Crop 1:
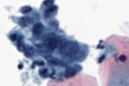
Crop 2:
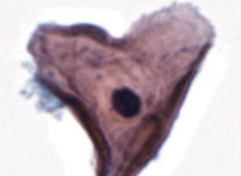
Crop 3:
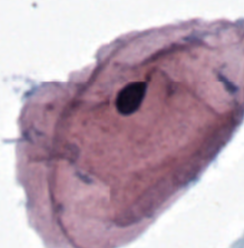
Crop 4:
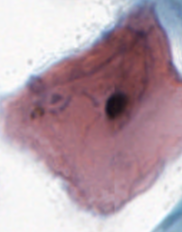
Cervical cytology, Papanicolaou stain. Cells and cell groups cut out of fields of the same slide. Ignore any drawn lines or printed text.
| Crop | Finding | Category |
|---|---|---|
| 1 | endocervical cell(s) | normal cellular component |
| 2 | superficial squamous cell(s) | normal cellular component |
| 3 | superficial squamous cell(s) | normal cellular component |
| 4 | superficial squamous cell(s) | normal cellular component |